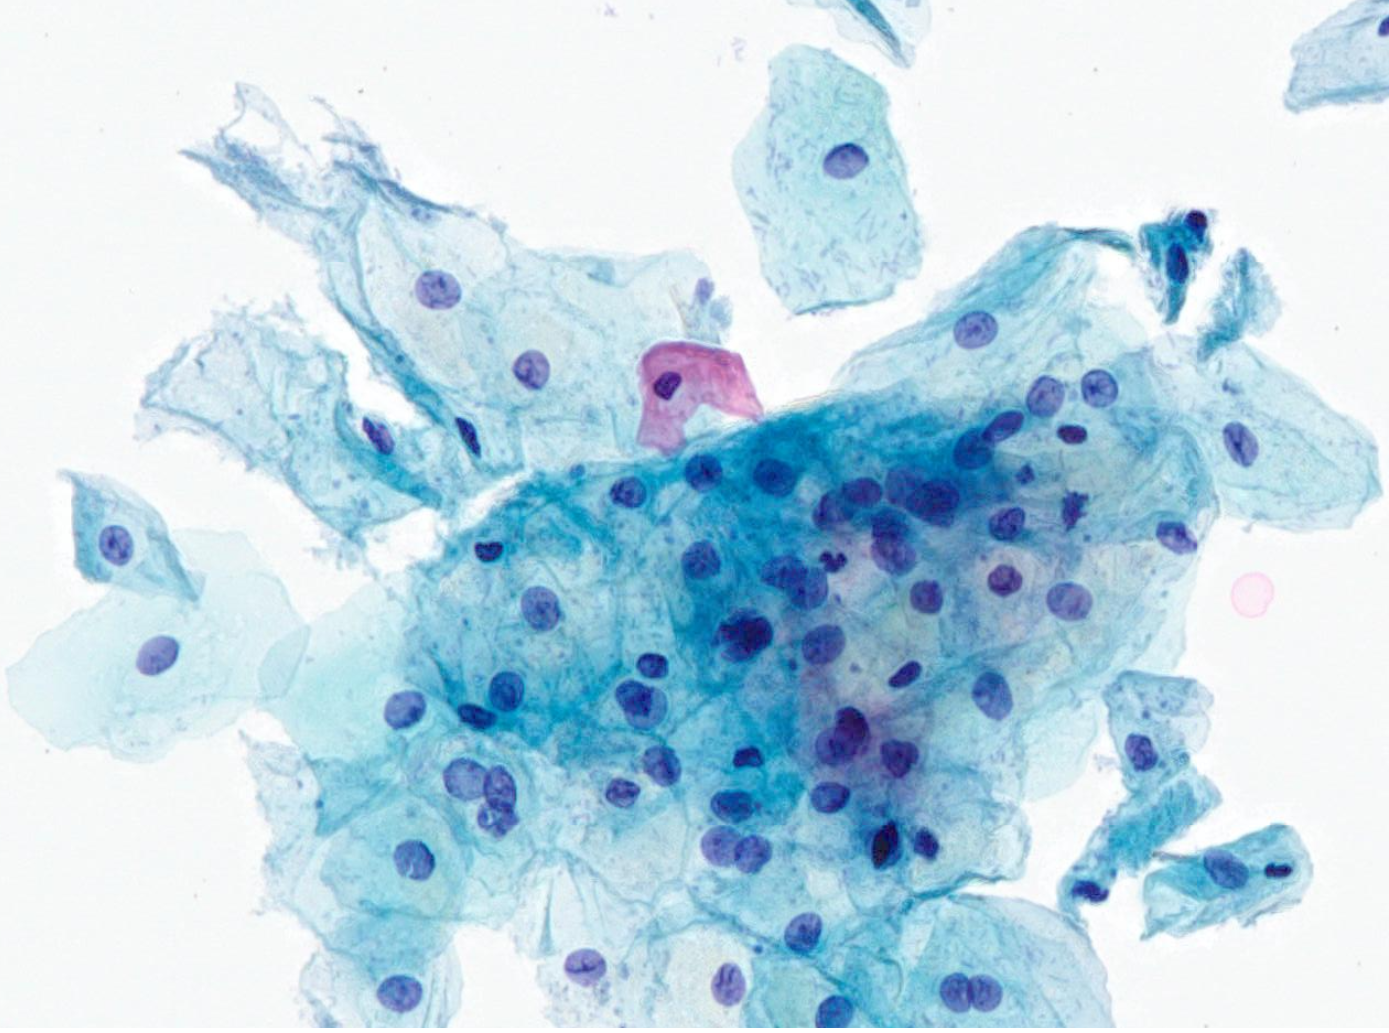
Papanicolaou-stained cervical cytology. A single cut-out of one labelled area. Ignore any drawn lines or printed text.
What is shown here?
Interpretation: intermediate squamous cell(s).